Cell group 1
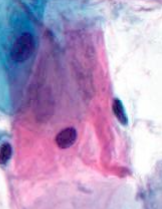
Pap test, light microscopy.
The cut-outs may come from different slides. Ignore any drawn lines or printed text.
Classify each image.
Read as superficial squamous cell(s).
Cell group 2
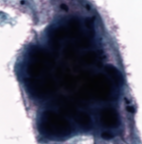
This shows adenocarcinoma, NOS.